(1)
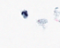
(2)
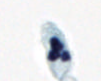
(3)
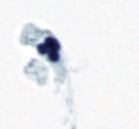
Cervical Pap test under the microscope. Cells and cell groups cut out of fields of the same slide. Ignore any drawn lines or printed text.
Image 1: neutrophil(s)
Image 2: neutrophil(s)
Image 3: neutrophil(s)